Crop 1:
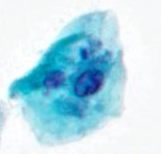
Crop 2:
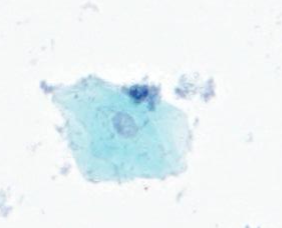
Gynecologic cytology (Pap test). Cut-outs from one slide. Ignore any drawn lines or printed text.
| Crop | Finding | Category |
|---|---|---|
| 1 | shift in flora suggestive of bacterial vaginosis | organism |
| 2 | superficial squamous cell(s) | normal cellular component |